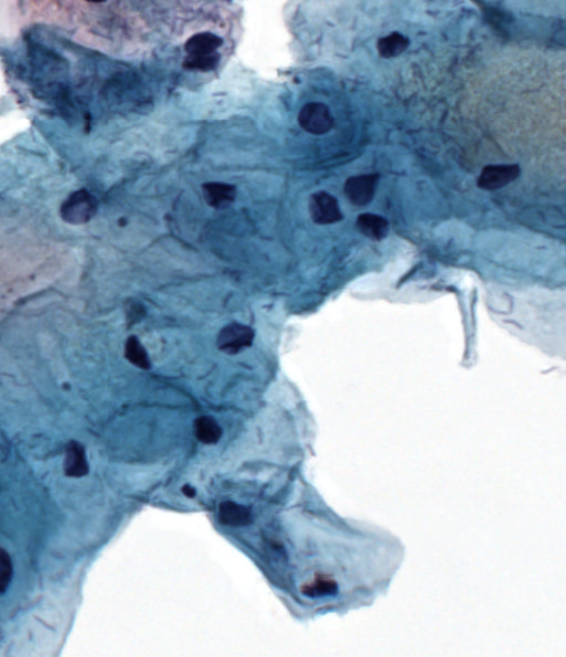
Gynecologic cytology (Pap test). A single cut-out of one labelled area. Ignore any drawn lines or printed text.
{"finding": "intermediate squamous cell(s)", "category": "normal cellular component"}